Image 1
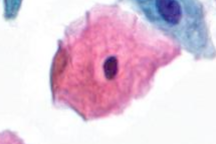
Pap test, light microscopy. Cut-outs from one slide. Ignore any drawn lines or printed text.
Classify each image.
This shows ASC-US.
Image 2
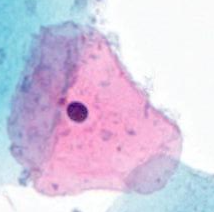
Superficial squamous cell(s). Category: normal cellular component.
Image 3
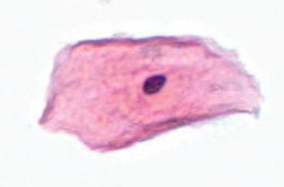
Superficial squamous cell(s). Category: normal cellular component.
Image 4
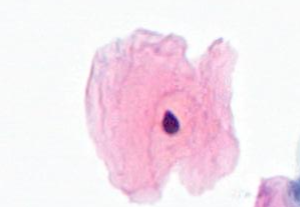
Superficial squamous cell(s). Category: normal cellular component.
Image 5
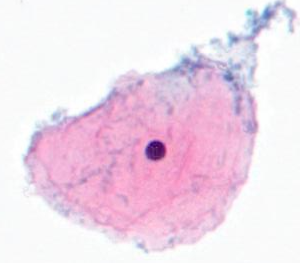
Superficial squamous cell(s). Category: normal cellular component.